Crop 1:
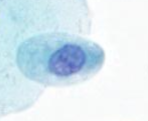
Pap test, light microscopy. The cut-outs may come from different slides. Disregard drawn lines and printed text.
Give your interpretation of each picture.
Interpretation: parabasal cell(s).
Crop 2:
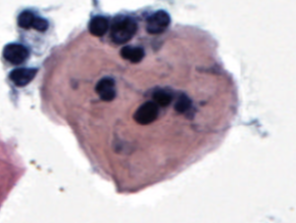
This shows superficial squamous cell(s).
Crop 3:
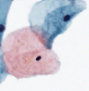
The finding here is superficial squamous cell(s).
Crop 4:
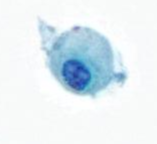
Interpretation: parabasal cell(s).